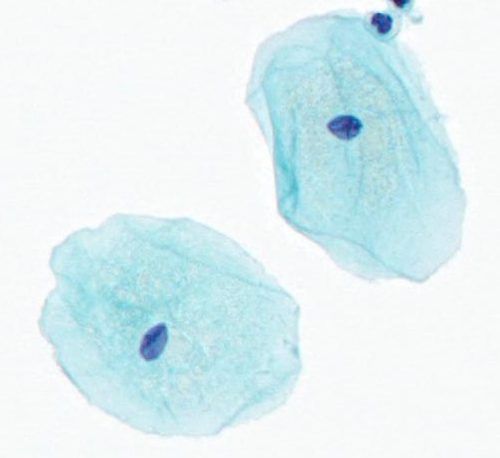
Cervical Pap test under the microscope.
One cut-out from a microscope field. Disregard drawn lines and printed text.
Intermediate squamous cell(s).